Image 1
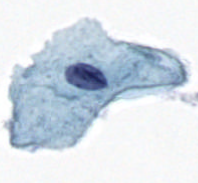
Gynecologic cytology (Pap test).
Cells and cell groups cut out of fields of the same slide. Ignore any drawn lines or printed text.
Finding: intermediate squamous cell(s)
Category: normal cellular component
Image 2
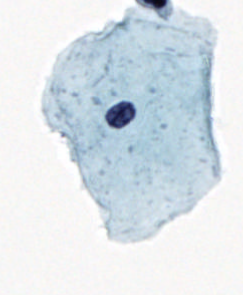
Finding: intermediate squamous cell(s)
Category: normal cellular component